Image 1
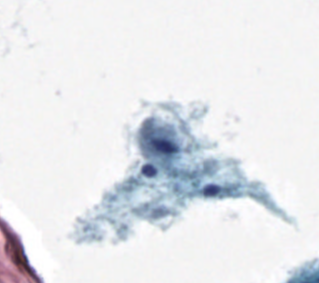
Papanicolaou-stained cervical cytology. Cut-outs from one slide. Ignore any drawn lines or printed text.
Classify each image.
Interpretation: Trichomonas vaginalis.
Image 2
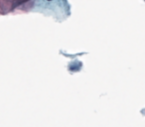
Interpretation: Trichomonas vaginalis.
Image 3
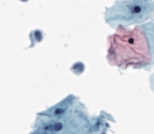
The finding here is Trichomonas vaginalis.
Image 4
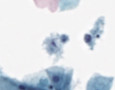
Seen here: Trichomonas vaginalis (category: organism).
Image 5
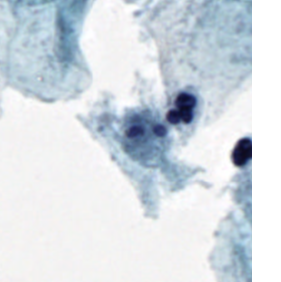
Read as Trichomonas vaginalis.
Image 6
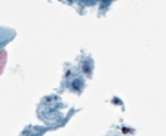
Seen here: Trichomonas vaginalis (category: organism).